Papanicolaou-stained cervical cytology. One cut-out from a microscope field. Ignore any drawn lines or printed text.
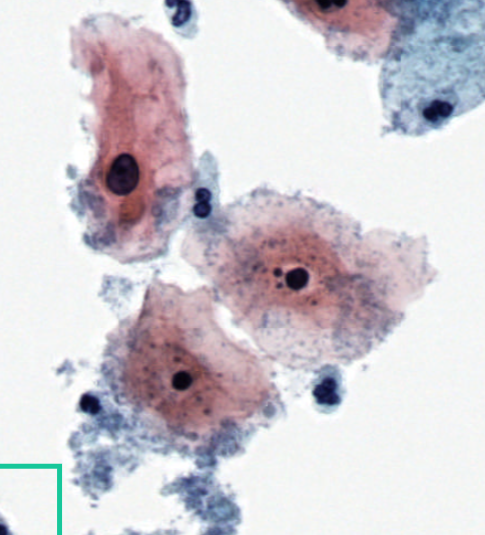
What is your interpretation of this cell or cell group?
Seen here: Gardnerella vaginalis (category: organism).